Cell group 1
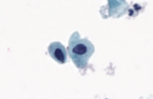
Gynecologic cytology (Pap test).
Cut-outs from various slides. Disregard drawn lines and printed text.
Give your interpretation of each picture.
The finding here is low-grade squamous intraepithelial lesion (LSIL).
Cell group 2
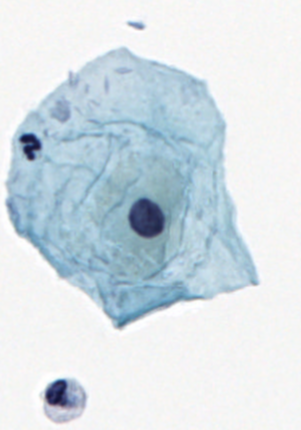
Read as intermediate squamous cell(s).
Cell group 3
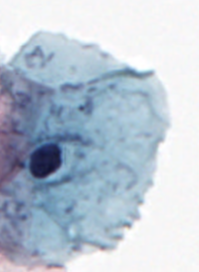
Read as superficial squamous cell(s).
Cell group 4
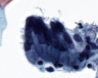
Endocervical glandular cell(s).
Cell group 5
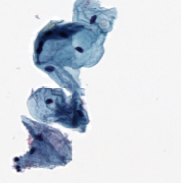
Intermediate squamous cell(s).